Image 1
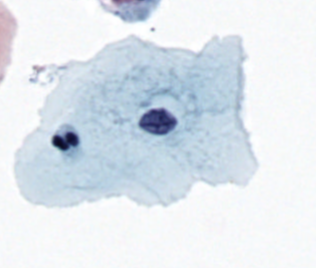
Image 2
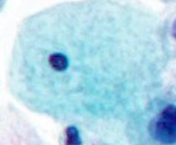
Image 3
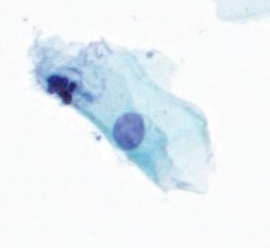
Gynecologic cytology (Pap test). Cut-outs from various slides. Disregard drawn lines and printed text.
{"image_1": "intermediate squamous cell(s)", "image_2": "superficial squamous cell(s)", "image_3": "intermediate squamous cell(s)"}